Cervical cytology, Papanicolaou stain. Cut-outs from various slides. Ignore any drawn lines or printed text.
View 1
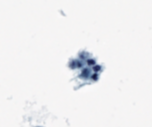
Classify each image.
Read as Trichomonas vaginalis.
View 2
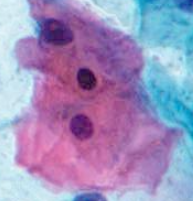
Superficial squamous cell(s). Category: normal cellular component.
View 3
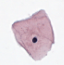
Superficial squamous cell(s).
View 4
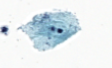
Interpretation: shift in flora suggestive of bacterial vaginosis.
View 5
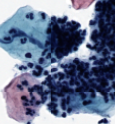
Read as polymorphonuclear neutrophil(s).
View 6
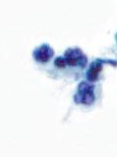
Read as polymorphonuclear neutrophil(s).